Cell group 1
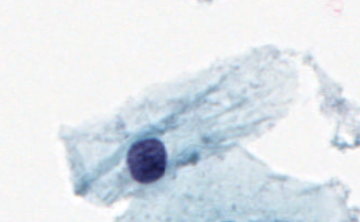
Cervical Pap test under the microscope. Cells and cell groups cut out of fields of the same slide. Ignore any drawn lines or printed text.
Intermediate squamous cell(s). Category: normal cellular component.
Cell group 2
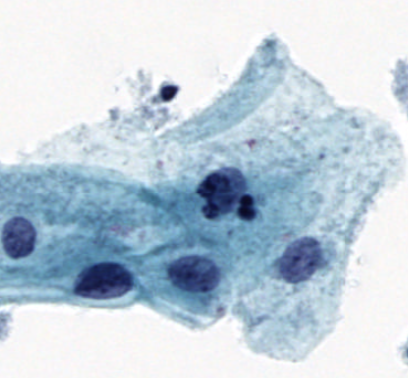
Read as intermediate squamous cell(s).
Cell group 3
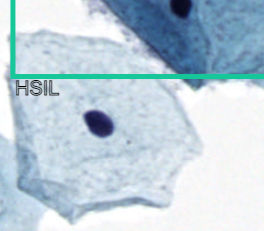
Seen here: intermediate squamous cell(s) (category: normal cellular component).
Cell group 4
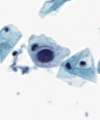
Read as low-grade squamous intraepithelial lesion (LSIL).
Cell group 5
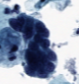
Atypical squamous cells, cannot exclude HSIL (ASC-H). Category: epithelial cell abnormality, squamous.
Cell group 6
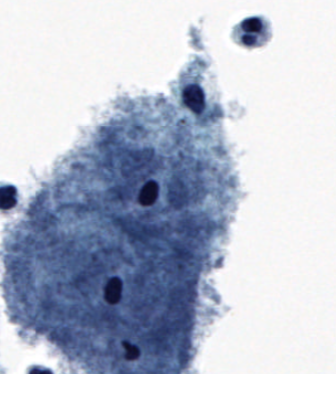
This shows shift in flora suggestive of bacterial vaginosis.